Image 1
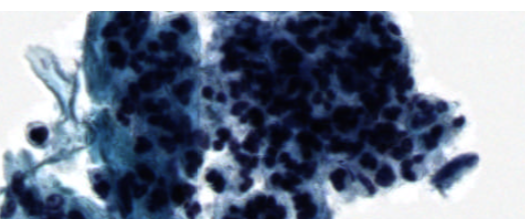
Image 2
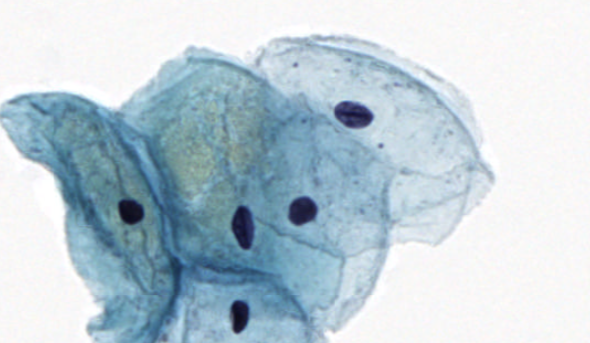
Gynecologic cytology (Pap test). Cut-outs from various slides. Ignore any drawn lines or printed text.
Image 1: polymorphonuclear neutrophil(s)
Image 2: intermediate squamous cell(s)